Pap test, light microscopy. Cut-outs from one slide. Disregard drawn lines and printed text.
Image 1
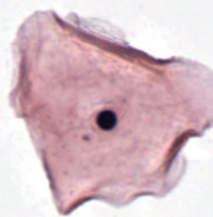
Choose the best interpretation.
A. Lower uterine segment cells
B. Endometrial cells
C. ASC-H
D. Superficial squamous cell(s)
D. Superficial squamous cell(s)
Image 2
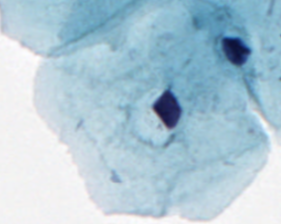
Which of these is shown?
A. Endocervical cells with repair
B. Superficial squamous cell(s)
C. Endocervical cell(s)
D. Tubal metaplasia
B. Superficial squamous cell(s)